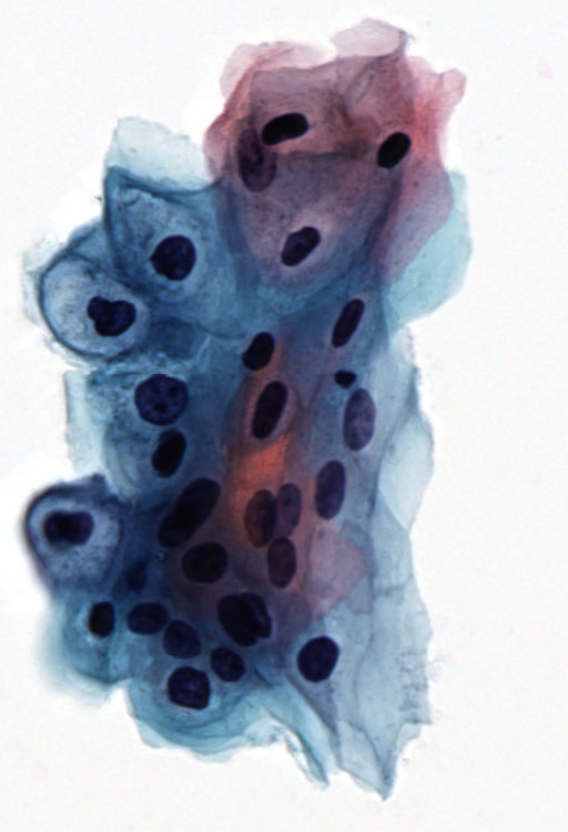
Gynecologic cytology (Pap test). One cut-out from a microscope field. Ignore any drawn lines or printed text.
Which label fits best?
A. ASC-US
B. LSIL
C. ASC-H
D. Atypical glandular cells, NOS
B. LSIL